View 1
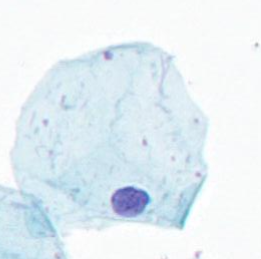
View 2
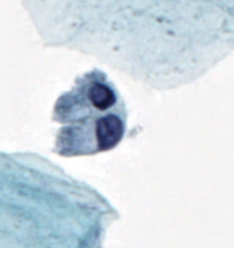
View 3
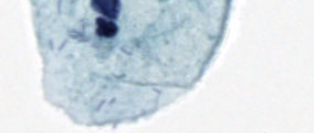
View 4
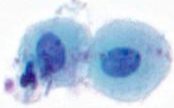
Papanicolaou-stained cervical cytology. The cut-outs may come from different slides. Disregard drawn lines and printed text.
View 1: intermediate squamous cell(s)
View 2: endocervical cell(s)
View 3: superficial squamous cell(s)
View 4: atypical squamous cells of undetermined significance (ASC-US)